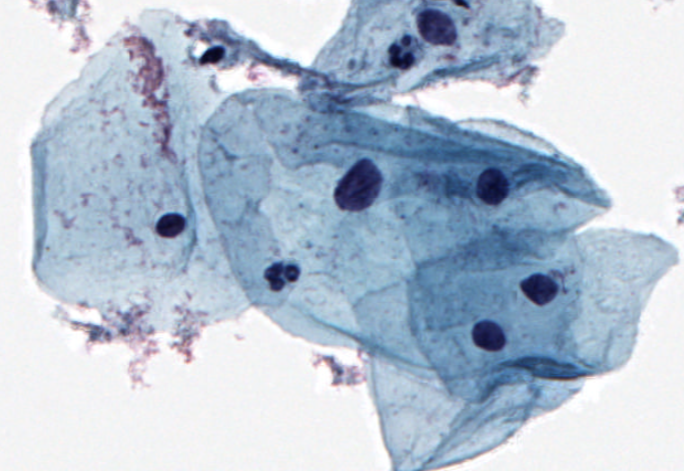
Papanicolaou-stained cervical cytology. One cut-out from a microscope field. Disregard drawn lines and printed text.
{"finding": "intermediate squamous cell(s)", "category": "normal cellular component"}